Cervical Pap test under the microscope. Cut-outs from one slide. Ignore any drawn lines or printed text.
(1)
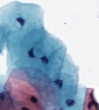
Seen here: intermediate squamous cell(s) (category: normal cellular component).
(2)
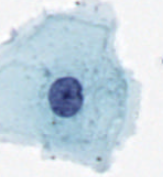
Read as intermediate squamous cell(s).
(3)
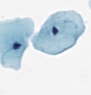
Interpretation: intermediate squamous cell(s).
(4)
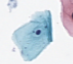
Interpretation: intermediate squamous cell(s).
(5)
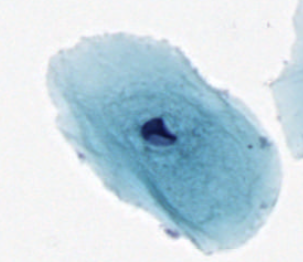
This shows intermediate squamous cell(s).